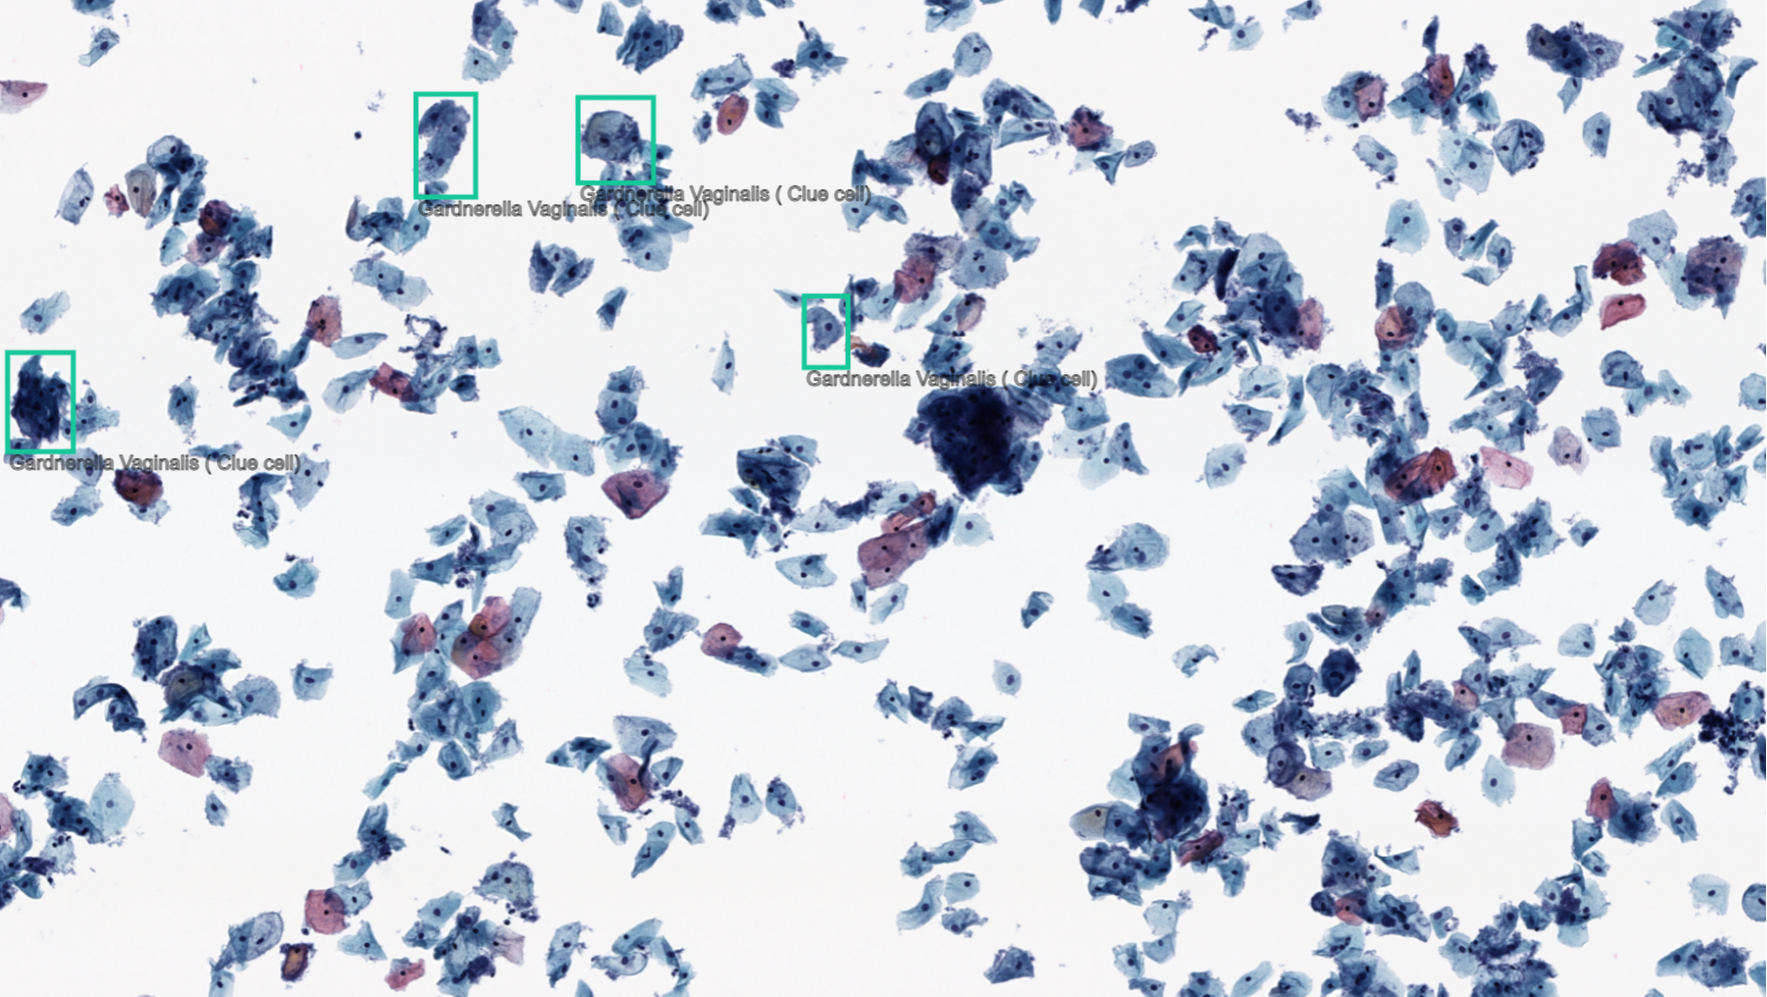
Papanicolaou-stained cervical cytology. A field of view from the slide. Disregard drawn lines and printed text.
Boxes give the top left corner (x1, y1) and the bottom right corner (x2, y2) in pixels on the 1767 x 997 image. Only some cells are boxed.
Gardnerella vaginalis (shift in flora suggestive of bacterial vaginosis) at x1=8, y1=353, x2=74, y2=452
Gardnerella vaginalis (shift in flora suggestive of bacterial vaginosis) at x1=130, y1=616, x2=180, y2=688
Gardnerella vaginalis (shift in flora suggestive of bacterial vaginosis) at x1=416, y1=95, x2=476, y2=198
Gardnerella vaginalis (shift in flora suggestive of bacterial vaginosis) at x1=579, y1=98, x2=654, y2=183
Gardnerella vaginalis (shift in flora suggestive of bacterial vaginosis) at x1=616, y1=9, x2=704, y2=70
Gardnerella vaginalis (shift in flora suggestive of bacterial vaginosis) at x1=805, y1=297, x2=848, y2=368
Gardnerella vaginalis (shift in flora suggestive of bacterial vaginosis) at x1=1263, y1=561, x2=1341, y2=602
Gardnerella vaginalis (shift in flora suggestive of bacterial vaginosis) at x1=1319, y1=646, x2=1369, y2=701
Gardnerella vaginalis (shift in flora suggestive of bacterial vaginosis) at x1=1511, y1=17, x2=1644, y2=100